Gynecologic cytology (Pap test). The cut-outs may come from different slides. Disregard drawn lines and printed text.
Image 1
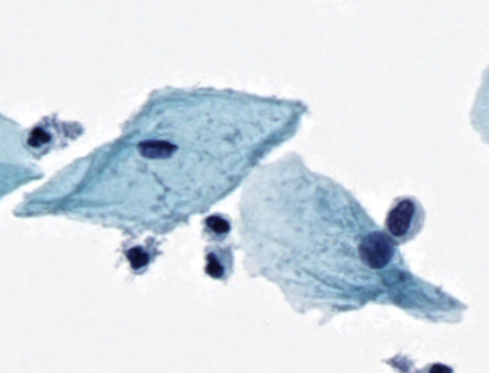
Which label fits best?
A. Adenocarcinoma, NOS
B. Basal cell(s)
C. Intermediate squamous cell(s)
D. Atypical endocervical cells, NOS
C. Intermediate squamous cell(s)
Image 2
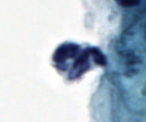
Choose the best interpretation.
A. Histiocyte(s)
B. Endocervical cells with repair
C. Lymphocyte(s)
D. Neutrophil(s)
D. Neutrophil(s)
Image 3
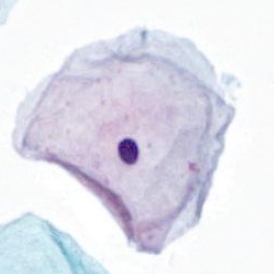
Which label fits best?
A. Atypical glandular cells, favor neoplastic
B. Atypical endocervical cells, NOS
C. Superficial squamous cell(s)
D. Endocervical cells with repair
C. Superficial squamous cell(s)